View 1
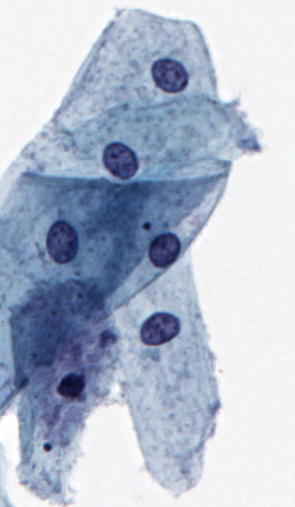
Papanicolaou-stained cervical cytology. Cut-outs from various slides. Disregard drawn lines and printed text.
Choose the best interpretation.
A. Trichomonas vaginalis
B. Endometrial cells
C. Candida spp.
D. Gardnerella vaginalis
D. Gardnerella vaginalis
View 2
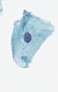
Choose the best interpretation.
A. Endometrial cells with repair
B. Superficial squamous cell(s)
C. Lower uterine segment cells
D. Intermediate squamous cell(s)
D. Intermediate squamous cell(s)
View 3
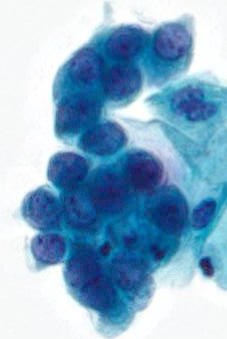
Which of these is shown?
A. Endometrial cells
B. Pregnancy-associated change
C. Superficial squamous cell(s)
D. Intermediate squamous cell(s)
A. Endometrial cells